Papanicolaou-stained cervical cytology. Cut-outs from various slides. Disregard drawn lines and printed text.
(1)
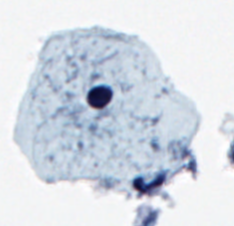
The finding here is superficial squamous cell(s).
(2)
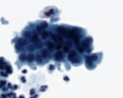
Read as endocervical glandular cell(s).
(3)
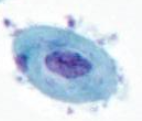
This shows squamous metaplasia.
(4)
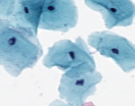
This shows intermediate squamous cell(s).
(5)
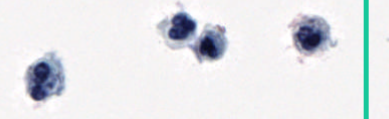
Neutrophil(s).
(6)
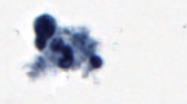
The finding here is neutrophil(s).
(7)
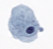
The finding here is intermediate squamous cell(s).
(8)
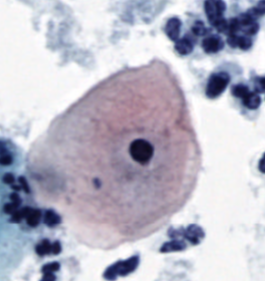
Seen here: superficial squamous cell(s) (category: normal cellular component).